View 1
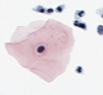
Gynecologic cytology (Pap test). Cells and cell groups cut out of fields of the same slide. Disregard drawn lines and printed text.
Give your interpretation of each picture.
This shows superficial squamous cell(s).
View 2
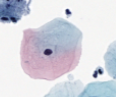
The finding here is superficial squamous cell(s).
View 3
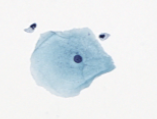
Superficial squamous cell(s).
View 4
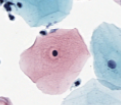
Superficial squamous cell(s). Category: normal cellular component.
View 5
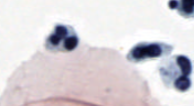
Read as polymorphonuclear neutrophil(s).